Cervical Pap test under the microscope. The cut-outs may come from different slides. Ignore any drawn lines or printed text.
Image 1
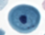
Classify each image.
This shows squamous metaplasia.
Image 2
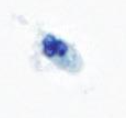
Polymorphonuclear neutrophil(s).
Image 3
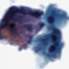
Seen here: Gardnerella vaginalis (shift in flora suggestive of bacterial vaginosis) (category: organism).
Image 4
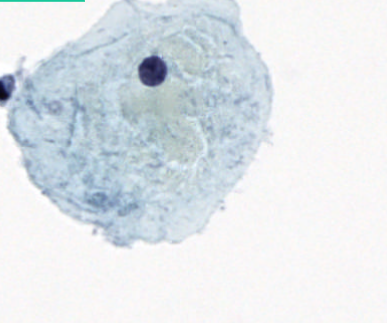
The finding here is intermediate squamous cell(s).